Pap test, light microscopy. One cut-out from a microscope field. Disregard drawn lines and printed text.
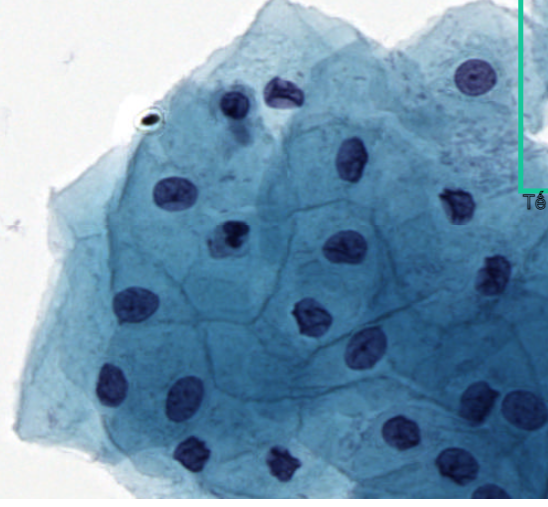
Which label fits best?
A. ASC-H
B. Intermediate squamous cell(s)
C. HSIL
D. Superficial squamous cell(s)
B. Intermediate squamous cell(s)